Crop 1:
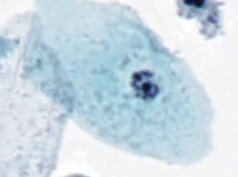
Gynecologic cytology (Pap test).
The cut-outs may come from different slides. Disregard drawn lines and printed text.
Superficial squamous cell(s). Category: normal cellular component.
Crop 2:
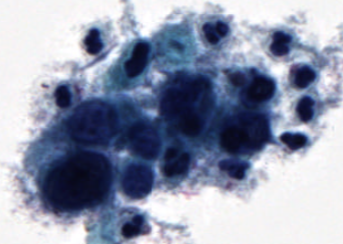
This shows ASC-H.
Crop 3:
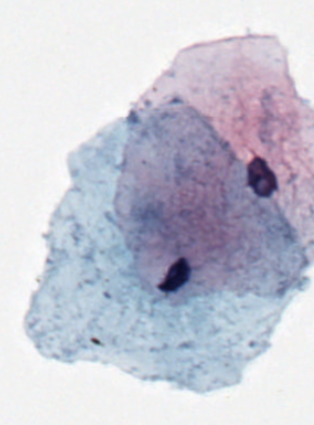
Superficial squamous cell(s).
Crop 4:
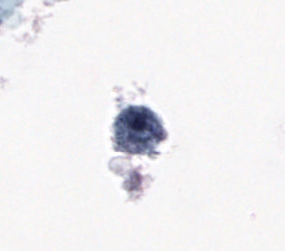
Seen here: Trichomonas vaginalis (category: organism).
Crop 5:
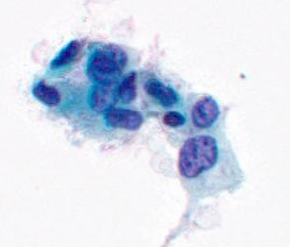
HSIL.
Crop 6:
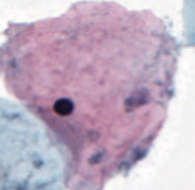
Superficial squamous cell(s). Category: normal cellular component.
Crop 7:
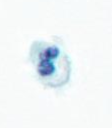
Read as neutrophil(s).
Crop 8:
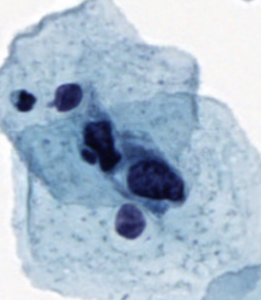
The finding here is ASC-H.